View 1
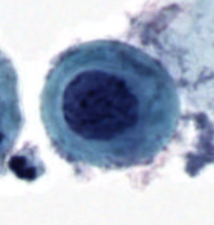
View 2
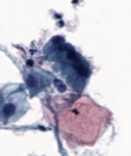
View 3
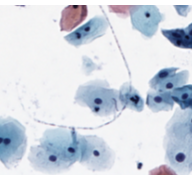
Cervical cytology, Papanicolaou stain.
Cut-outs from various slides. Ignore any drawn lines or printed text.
View 1: ASC-H
View 2: endocervical cell(s)
View 3: Candida spp.